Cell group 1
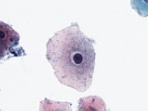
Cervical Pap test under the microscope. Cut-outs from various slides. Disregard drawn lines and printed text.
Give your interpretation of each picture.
The finding here is squamous cell(s) with a perinuclear halo.
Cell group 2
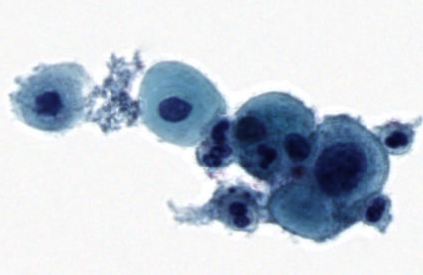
Parabasal cell(s). Category: normal cellular component.
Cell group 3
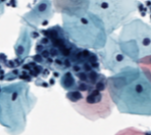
Read as endocervical cell(s).
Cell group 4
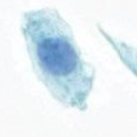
Read as squamous metaplasia.